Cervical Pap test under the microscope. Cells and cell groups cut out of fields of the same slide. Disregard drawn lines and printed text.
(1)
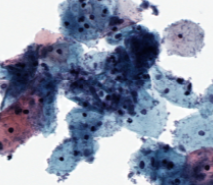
Seen here: Gardnerella vaginalis (shift in flora suggestive of bacterial vaginosis) (category: organism).
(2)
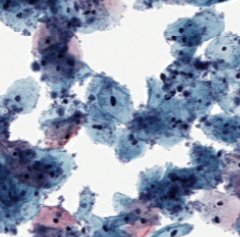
Gardnerella vaginalis (shift in flora suggestive of bacterial vaginosis).
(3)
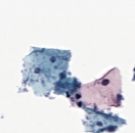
Gardnerella vaginalis (shift in flora suggestive of bacterial vaginosis). Category: organism.
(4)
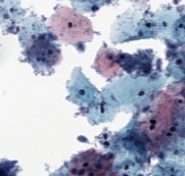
Interpretation: Gardnerella vaginalis (shift in flora suggestive of bacterial vaginosis).
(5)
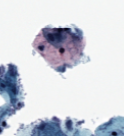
The finding here is Gardnerella vaginalis (shift in flora suggestive of bacterial vaginosis).